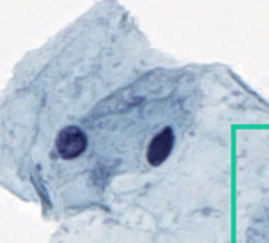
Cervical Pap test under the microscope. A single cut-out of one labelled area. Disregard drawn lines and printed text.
{"finding": "intermediate squamous cell(s)", "category": "normal cellular component"}